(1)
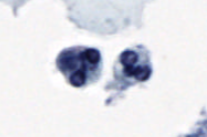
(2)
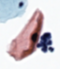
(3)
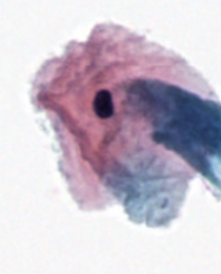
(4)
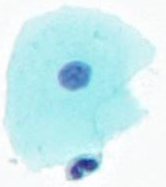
Cervical Pap test under the microscope.
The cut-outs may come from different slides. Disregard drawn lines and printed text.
Image 1: neutrophil(s)
Image 2: ASC-US
Image 3: superficial squamous cell(s)
Image 4: intermediate squamous cell(s)